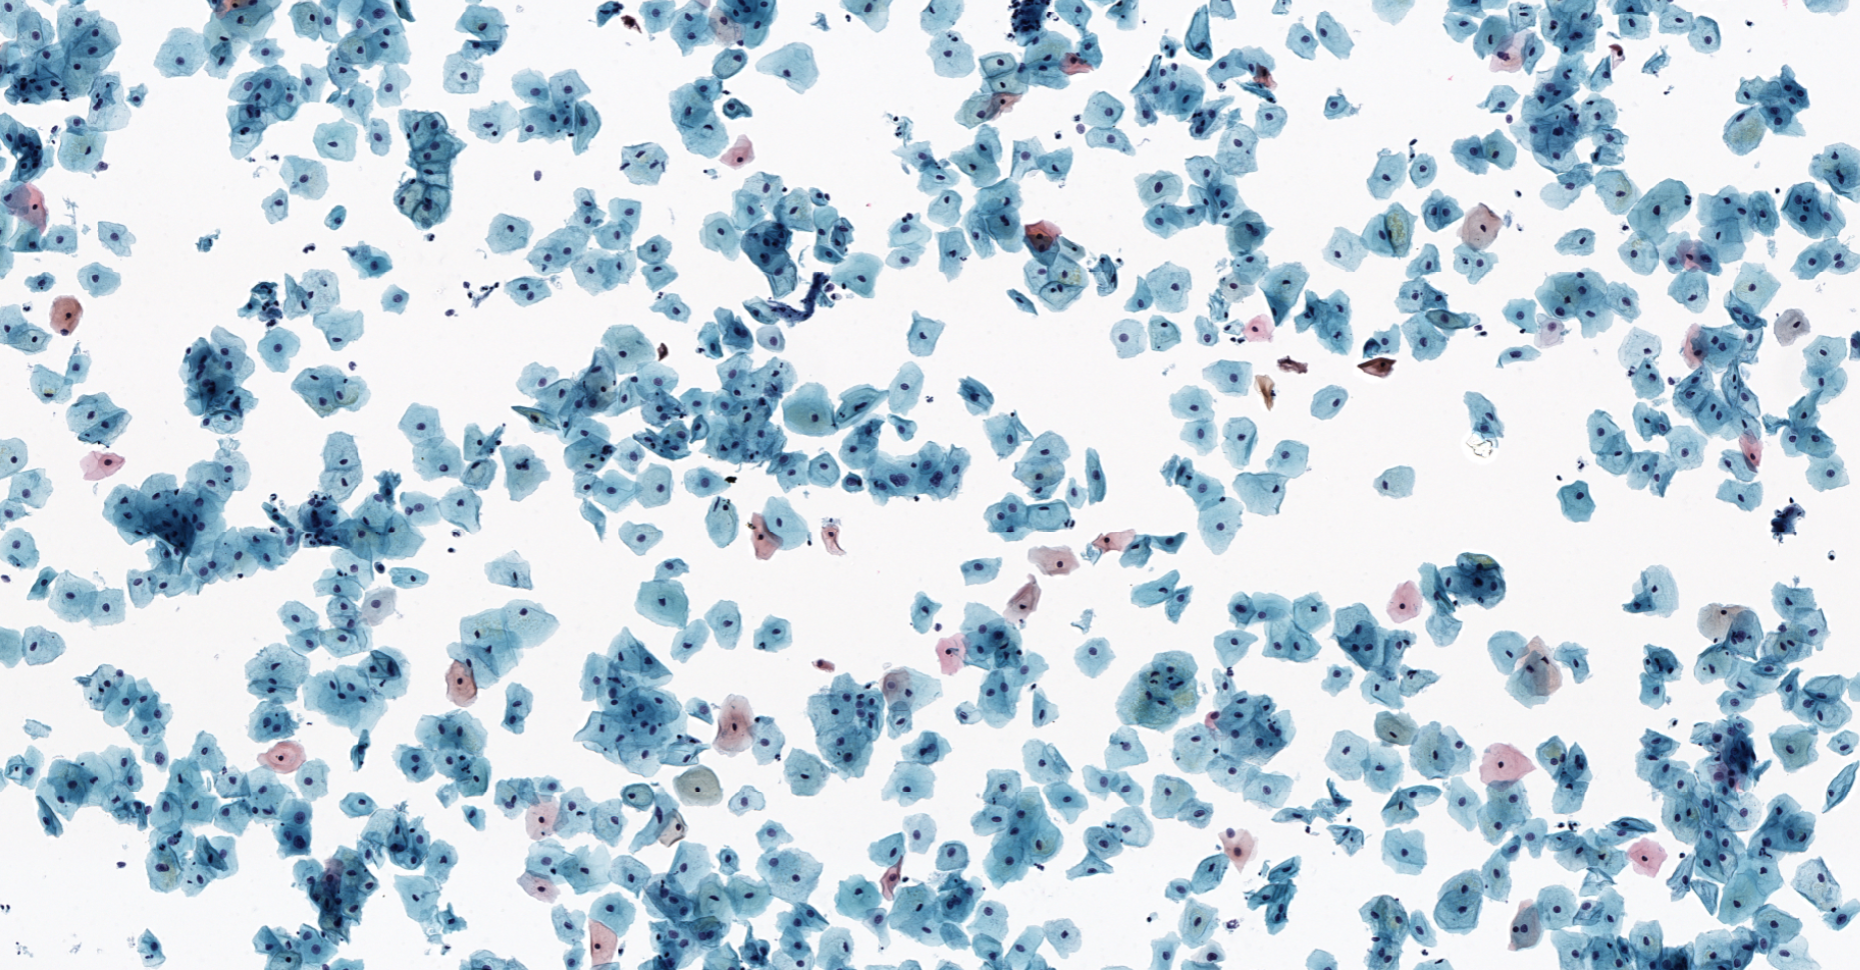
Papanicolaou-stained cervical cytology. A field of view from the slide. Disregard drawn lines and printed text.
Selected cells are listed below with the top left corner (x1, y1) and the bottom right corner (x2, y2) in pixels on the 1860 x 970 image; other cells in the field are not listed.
1. Atypical squamous cells of undetermined significance (ASC-US): x1=822, y1=429, x2=1016, y2=536